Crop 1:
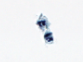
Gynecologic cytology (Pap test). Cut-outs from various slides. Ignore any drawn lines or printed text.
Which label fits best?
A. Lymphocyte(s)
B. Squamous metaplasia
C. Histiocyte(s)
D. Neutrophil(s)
D. Neutrophil(s)
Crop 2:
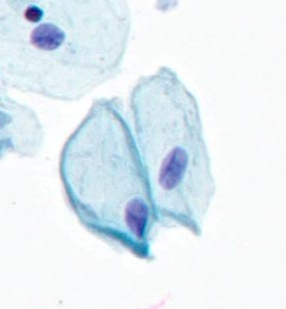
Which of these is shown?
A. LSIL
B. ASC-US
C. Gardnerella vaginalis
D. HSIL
B. ASC-US
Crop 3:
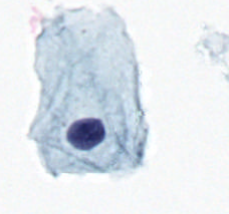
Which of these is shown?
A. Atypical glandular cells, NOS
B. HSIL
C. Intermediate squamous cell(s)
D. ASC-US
C. Intermediate squamous cell(s)